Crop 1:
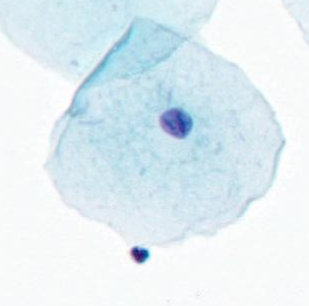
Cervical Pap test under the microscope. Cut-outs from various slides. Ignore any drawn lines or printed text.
Intermediate squamous cell(s). Category: normal cellular component.
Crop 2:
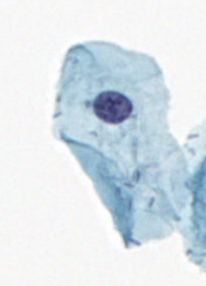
Intermediate squamous cell(s). Category: normal cellular component.
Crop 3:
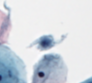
This shows Trichomonas vaginalis.
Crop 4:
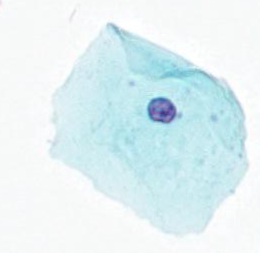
This shows intermediate squamous cell(s).
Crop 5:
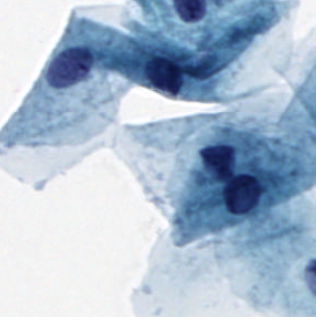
Interpretation: intermediate squamous cell(s).
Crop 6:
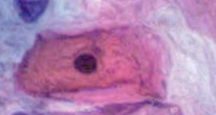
Read as atypical squamous cells of undetermined significance (ASC-US).
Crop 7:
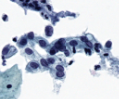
This shows LSIL.
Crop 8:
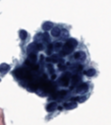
The finding here is endometrial cells.